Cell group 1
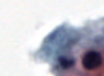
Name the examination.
Papanicolaou-stained cervical cytology.
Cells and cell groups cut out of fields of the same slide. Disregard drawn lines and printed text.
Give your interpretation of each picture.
Trichomonas vaginalis.
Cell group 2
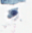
This shows Trichomonas vaginalis.
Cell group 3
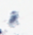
Trichomonas vaginalis. Category: organism.
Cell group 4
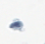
The finding here is Trichomonas vaginalis.
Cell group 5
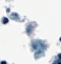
Interpretation: Trichomonas vaginalis.